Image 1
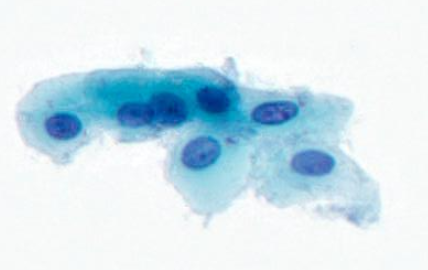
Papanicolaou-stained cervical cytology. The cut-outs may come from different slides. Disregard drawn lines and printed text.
Finding: parabasal cell(s)
Category: normal cellular component
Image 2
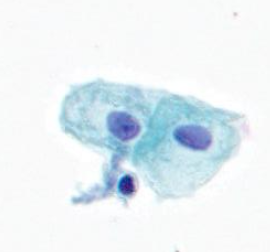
Finding: ASC-US
Category: epithelial cell abnormality, squamous
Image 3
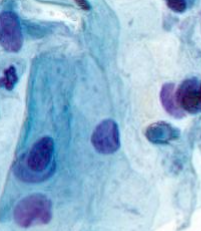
Finding: intermediate squamous cell(s)
Category: normal cellular component